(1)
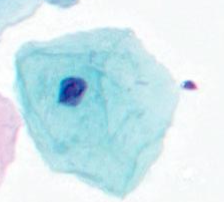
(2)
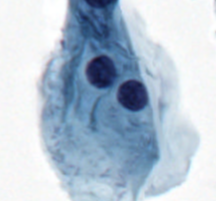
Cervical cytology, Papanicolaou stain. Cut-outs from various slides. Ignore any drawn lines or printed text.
Image 1: intermediate squamous cell(s)
Image 2: intermediate squamous cell(s)